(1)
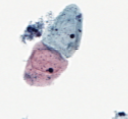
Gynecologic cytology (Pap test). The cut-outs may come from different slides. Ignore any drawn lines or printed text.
Read as superficial squamous cell(s).
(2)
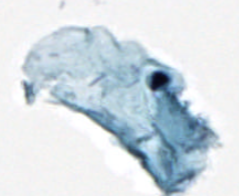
Interpretation: intermediate squamous cell(s).
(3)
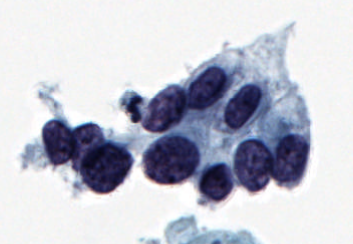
HSIL.
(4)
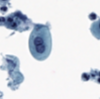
Seen here: atypical squamous cells of undetermined significance (ASC-US) (category: epithelial cell abnormality, squamous).
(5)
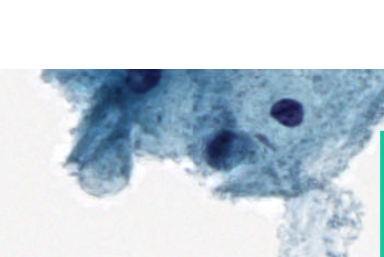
Interpretation: Gardnerella vaginalis.
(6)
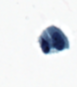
Endocervical glandular cell(s). Category: normal cellular component.
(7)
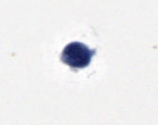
The finding here is lymphocyte(s).
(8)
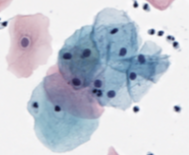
Read as intermediate squamous cell(s).